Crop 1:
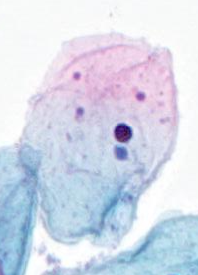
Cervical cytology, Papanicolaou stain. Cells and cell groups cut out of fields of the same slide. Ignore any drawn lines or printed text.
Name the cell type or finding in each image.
Interpretation: superficial squamous cell(s).
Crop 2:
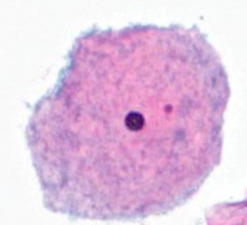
The finding here is Gardnerella vaginalis.
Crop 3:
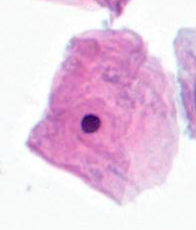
Interpretation: superficial squamous cell(s).
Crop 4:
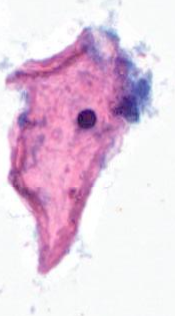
This shows Gardnerella vaginalis.
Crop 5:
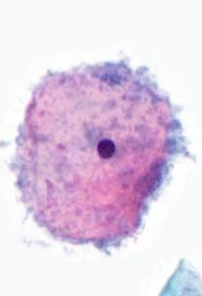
The finding here is Gardnerella vaginalis.